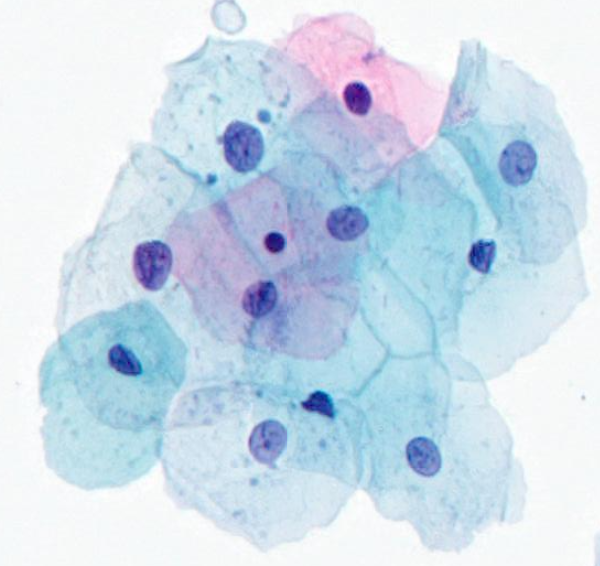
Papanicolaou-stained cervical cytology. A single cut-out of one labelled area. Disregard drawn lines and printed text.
This shows intermediate squamous cell(s).